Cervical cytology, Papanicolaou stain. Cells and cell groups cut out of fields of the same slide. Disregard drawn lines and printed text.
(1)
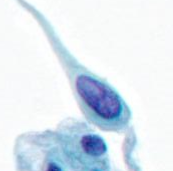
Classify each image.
High-grade squamous intraepithelial lesion (HSIL). Category: epithelial cell abnormality, squamous.
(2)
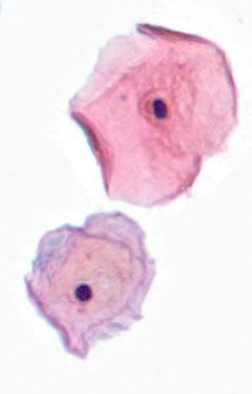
Seen here: superficial squamous cell(s) (category: normal cellular component).
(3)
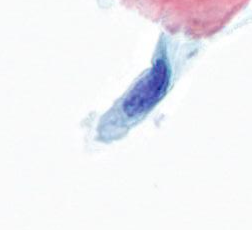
This shows high-grade squamous intraepithelial lesion (HSIL).
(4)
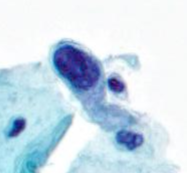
Read as high-grade squamous intraepithelial lesion (HSIL).